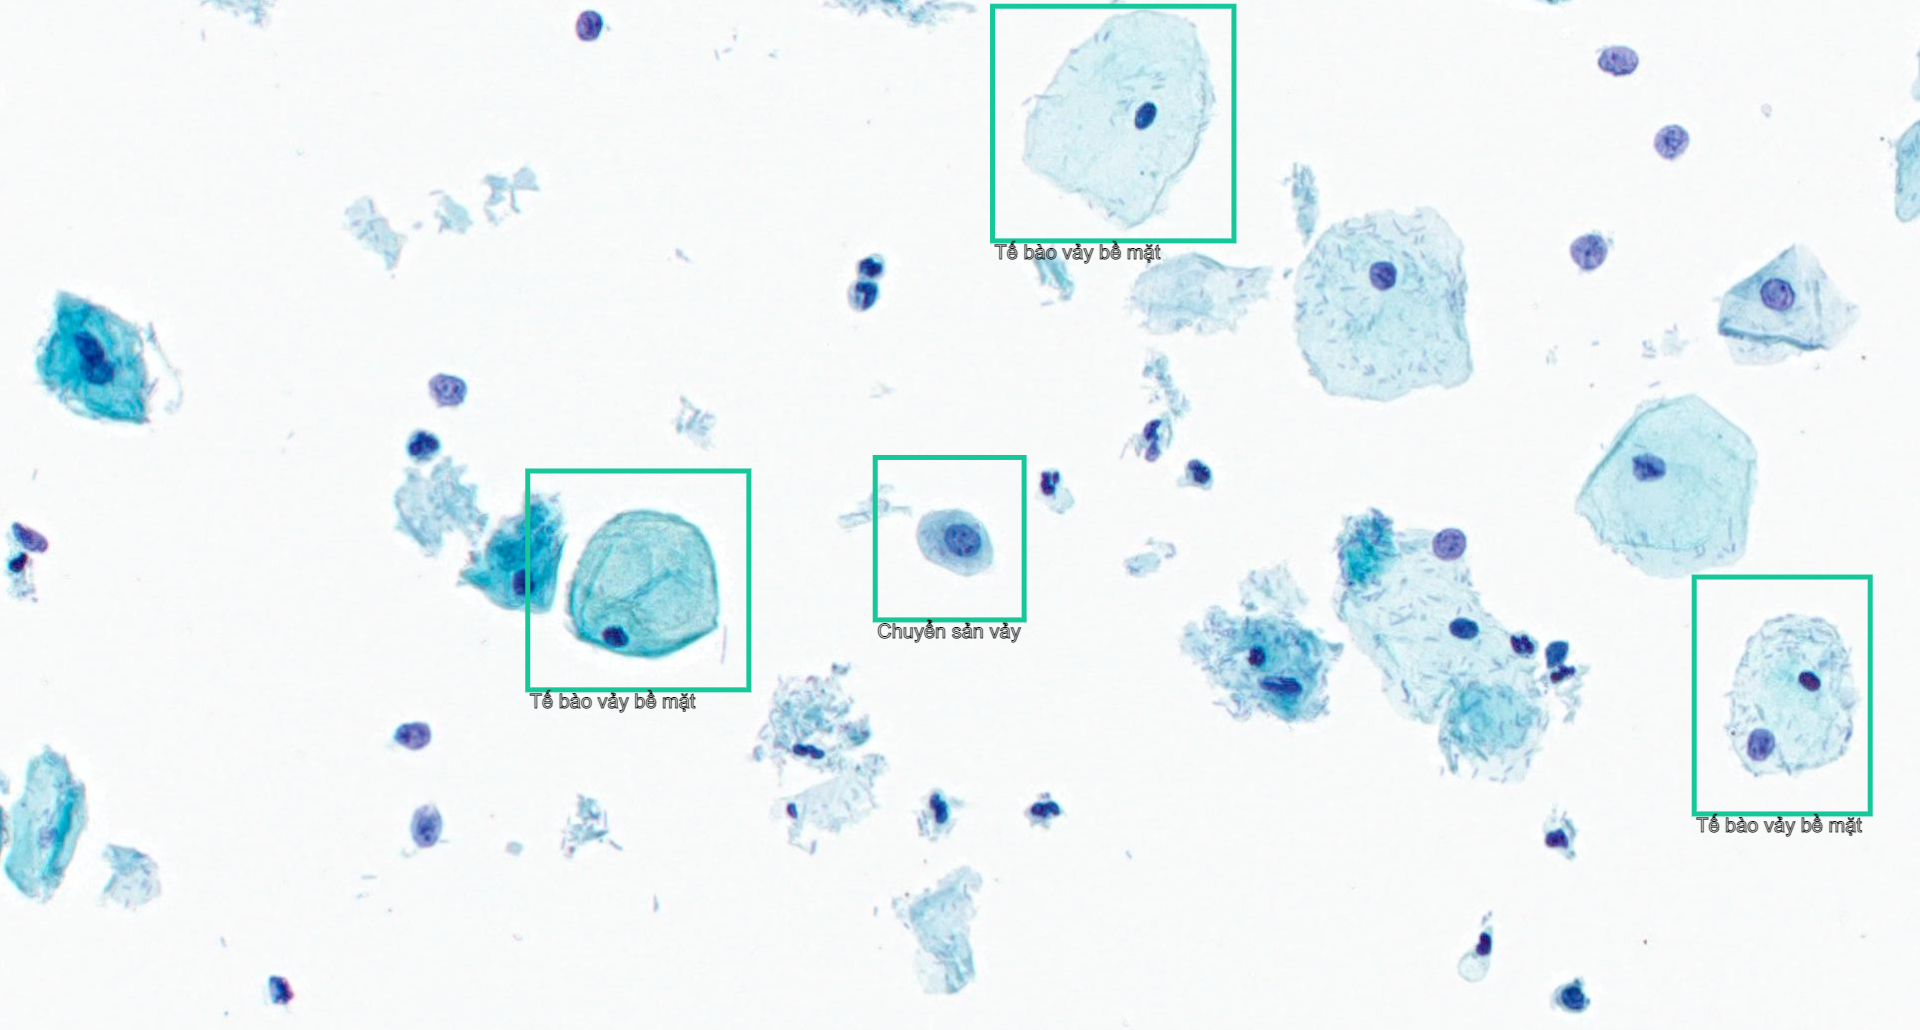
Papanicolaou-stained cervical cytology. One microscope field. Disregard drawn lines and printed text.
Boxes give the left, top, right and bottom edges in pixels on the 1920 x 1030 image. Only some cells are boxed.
- left=444, top=457, right=573, bottom=629: superficial squamous cell(s)
- left=528, top=471, right=749, bottom=690: superficial squamous cell(s)
- left=875, top=457, right=1024, bottom=620: squamous metaplasia
- left=993, top=6, right=1234, bottom=241: superficial squamous cell(s)
- left=1150, top=577, right=1383, bottom=749: superficial squamous cell(s)
- left=1321, top=495, right=1532, bottom=712: superficial squamous cell(s)
- left=1694, top=577, right=1870, bottom=814: superficial squamous cell(s)